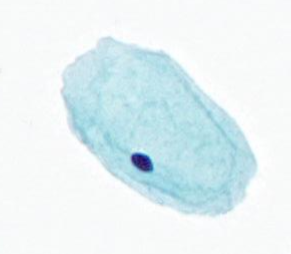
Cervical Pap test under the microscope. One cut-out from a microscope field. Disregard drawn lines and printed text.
Finding: superficial squamous cell(s)
Category: normal cellular component